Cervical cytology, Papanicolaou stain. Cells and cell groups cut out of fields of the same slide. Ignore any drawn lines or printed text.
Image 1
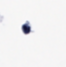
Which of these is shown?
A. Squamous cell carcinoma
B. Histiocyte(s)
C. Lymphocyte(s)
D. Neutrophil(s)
D. Neutrophil(s)
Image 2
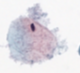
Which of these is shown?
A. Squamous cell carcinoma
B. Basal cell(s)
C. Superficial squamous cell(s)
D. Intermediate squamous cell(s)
C. Superficial squamous cell(s)
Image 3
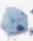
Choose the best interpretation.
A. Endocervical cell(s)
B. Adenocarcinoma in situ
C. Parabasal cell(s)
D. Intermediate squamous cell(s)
D. Intermediate squamous cell(s)